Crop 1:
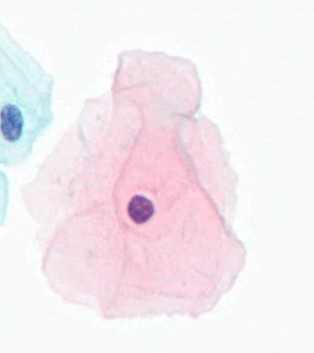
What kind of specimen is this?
Gynecologic cytology (Pap test).
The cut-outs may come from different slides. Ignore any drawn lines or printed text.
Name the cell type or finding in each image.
Interpretation: superficial squamous cell(s).
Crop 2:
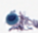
Squamous metaplasia. Category: non-neoplastic finding.
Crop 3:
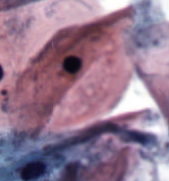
The finding here is superficial squamous cell(s).
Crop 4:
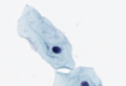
The finding here is intermediate squamous cell(s).
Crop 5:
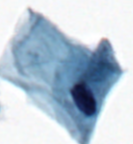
Seen here: intermediate squamous cell(s) (category: normal cellular component).
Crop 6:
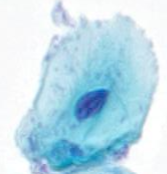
This shows intermediate squamous cell(s).
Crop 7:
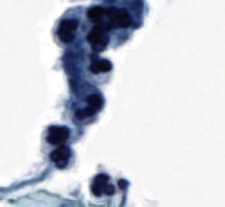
Interpretation: neutrophil(s).
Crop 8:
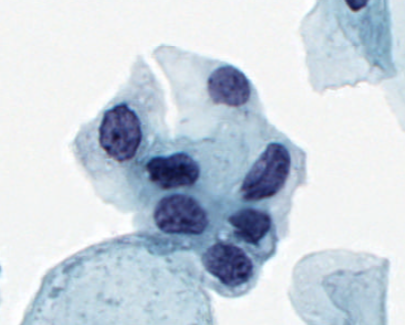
Interpretation: atypical squamous cells, cannot exclude HSIL (ASC-H).